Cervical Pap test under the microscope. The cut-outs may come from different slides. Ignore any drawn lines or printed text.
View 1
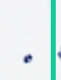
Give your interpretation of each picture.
Polymorphonuclear neutrophil(s).
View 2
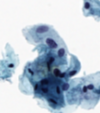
This shows ASC-US.
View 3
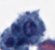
LSIL.
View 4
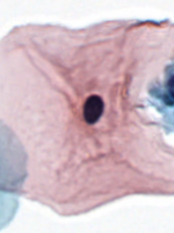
Superficial squamous cell(s).
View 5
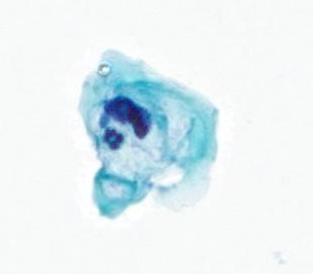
The finding here is ASC-US.
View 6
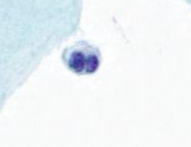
Read as polymorphonuclear neutrophil(s).
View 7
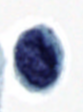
High-grade squamous intraepithelial lesion (HSIL).
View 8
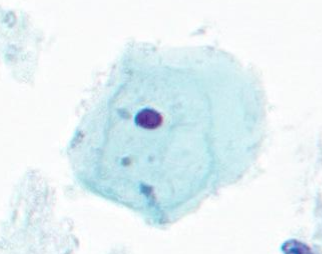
The finding here is superficial squamous cell(s).